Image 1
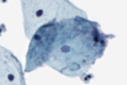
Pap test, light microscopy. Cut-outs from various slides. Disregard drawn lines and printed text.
Finding: Gardnerella vaginalis (shift in flora suggestive of bacterial vaginosis)
Category: organism
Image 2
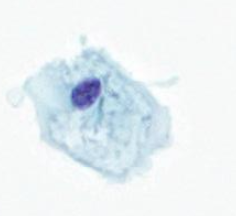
Finding: superficial squamous cell(s)
Category: normal cellular component
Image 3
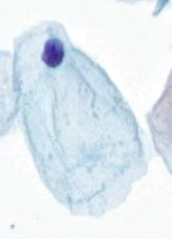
Finding: intermediate squamous cell(s)
Category: normal cellular component
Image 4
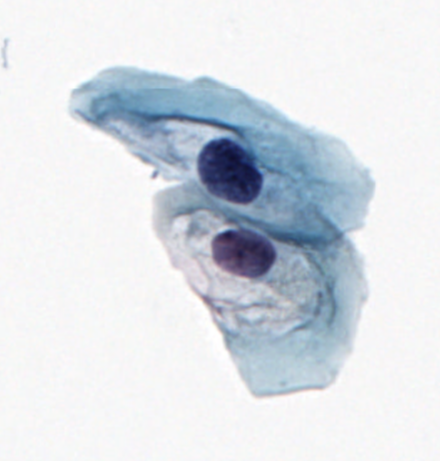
Finding: LSIL
Category: epithelial cell abnormality, squamous
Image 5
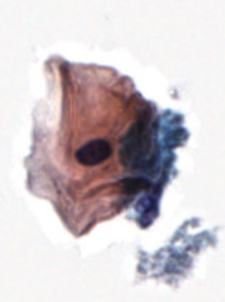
Finding: superficial squamous cell(s)
Category: normal cellular component
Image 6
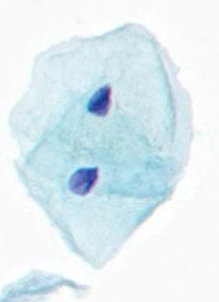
Finding: intermediate squamous cell(s)
Category: normal cellular component
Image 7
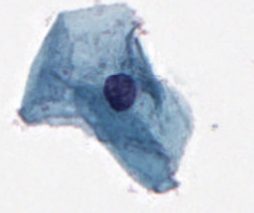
Finding: intermediate squamous cell(s)
Category: normal cellular component
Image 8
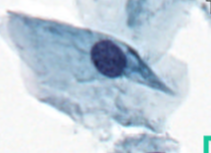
Finding: intermediate squamous cell(s)
Category: normal cellular component